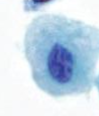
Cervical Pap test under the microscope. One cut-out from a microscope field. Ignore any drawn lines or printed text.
{"finding": "ASC-US", "category": "epithelial cell abnormality, squamous"}